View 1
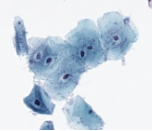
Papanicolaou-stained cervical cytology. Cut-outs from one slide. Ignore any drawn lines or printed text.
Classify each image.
Interpretation: squamous cell(s) with a perinuclear halo.
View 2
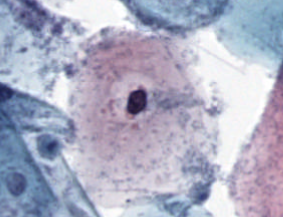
The finding here is squamous cell(s) with a perinuclear halo.
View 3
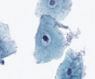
Squamous cell(s) with a perinuclear halo.
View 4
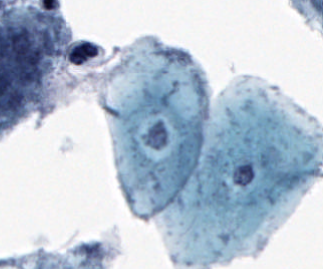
Squamous cell(s) with a perinuclear halo.
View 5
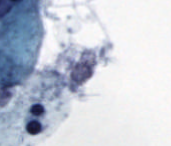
Interpretation: Trichomonas vaginalis.